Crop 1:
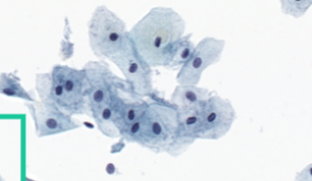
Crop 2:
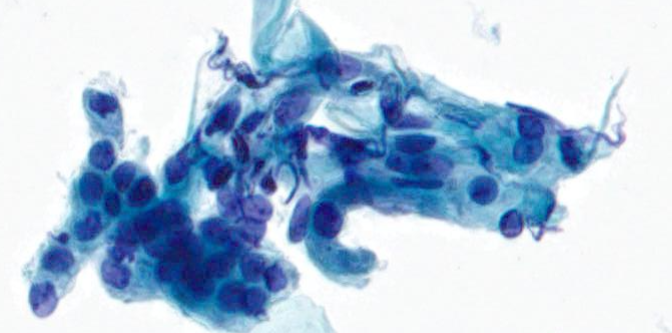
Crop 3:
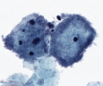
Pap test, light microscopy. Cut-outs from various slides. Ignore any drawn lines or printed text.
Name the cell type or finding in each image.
Crop 1: intermediate squamous cell(s)
Crop 2: endocervical cell(s)
Crop 3: shift in flora suggestive of bacterial vaginosis